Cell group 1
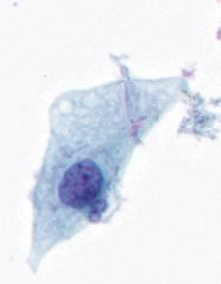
Cervical cytology, Papanicolaou stain.
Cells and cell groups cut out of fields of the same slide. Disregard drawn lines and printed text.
Finding: low-grade squamous intraepithelial lesion (LSIL)
Category: epithelial cell abnormality, squamous
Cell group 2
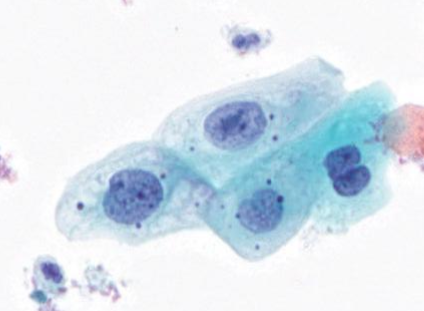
Finding: ASC-US
Category: epithelial cell abnormality, squamous
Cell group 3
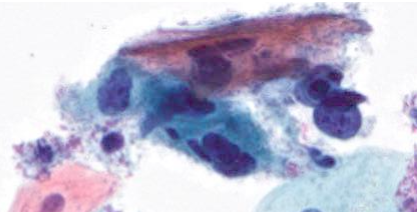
Finding: low-grade squamous intraepithelial lesion (LSIL)
Category: epithelial cell abnormality, squamous
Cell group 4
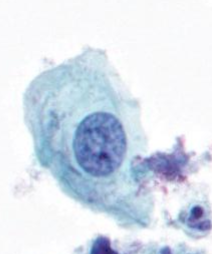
Finding: atypical squamous cells, cannot exclude HSIL (ASC-H)
Category: epithelial cell abnormality, squamous
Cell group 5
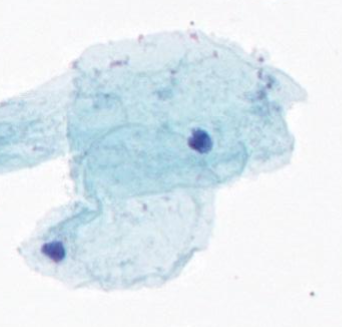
Finding: superficial squamous cell(s)
Category: normal cellular component
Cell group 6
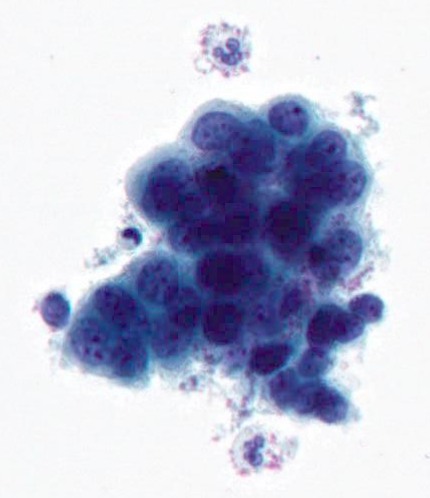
Finding: atypical squamous cells, cannot exclude HSIL (ASC-H)
Category: epithelial cell abnormality, squamous
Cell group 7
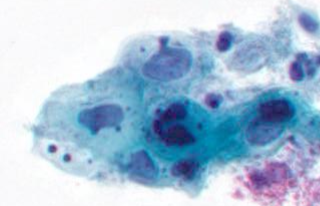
Finding: low-grade squamous intraepithelial lesion (LSIL)
Category: epithelial cell abnormality, squamous
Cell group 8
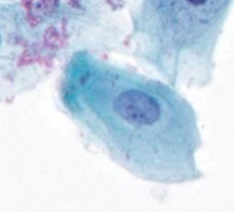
Finding: ASC-US
Category: epithelial cell abnormality, squamous